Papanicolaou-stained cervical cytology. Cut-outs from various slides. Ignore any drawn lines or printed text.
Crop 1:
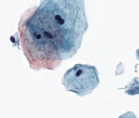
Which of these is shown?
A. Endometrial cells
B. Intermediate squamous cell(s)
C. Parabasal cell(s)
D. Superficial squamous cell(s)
D. Superficial squamous cell(s)
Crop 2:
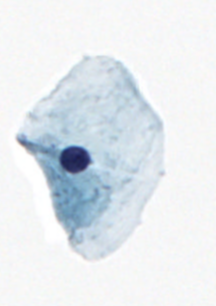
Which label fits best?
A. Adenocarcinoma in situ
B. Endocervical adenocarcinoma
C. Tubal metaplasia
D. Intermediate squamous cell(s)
D. Intermediate squamous cell(s)
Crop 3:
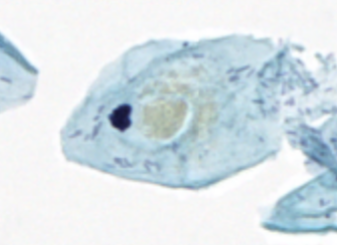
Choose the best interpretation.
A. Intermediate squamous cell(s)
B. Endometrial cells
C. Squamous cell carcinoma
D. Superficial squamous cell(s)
D. Superficial squamous cell(s)